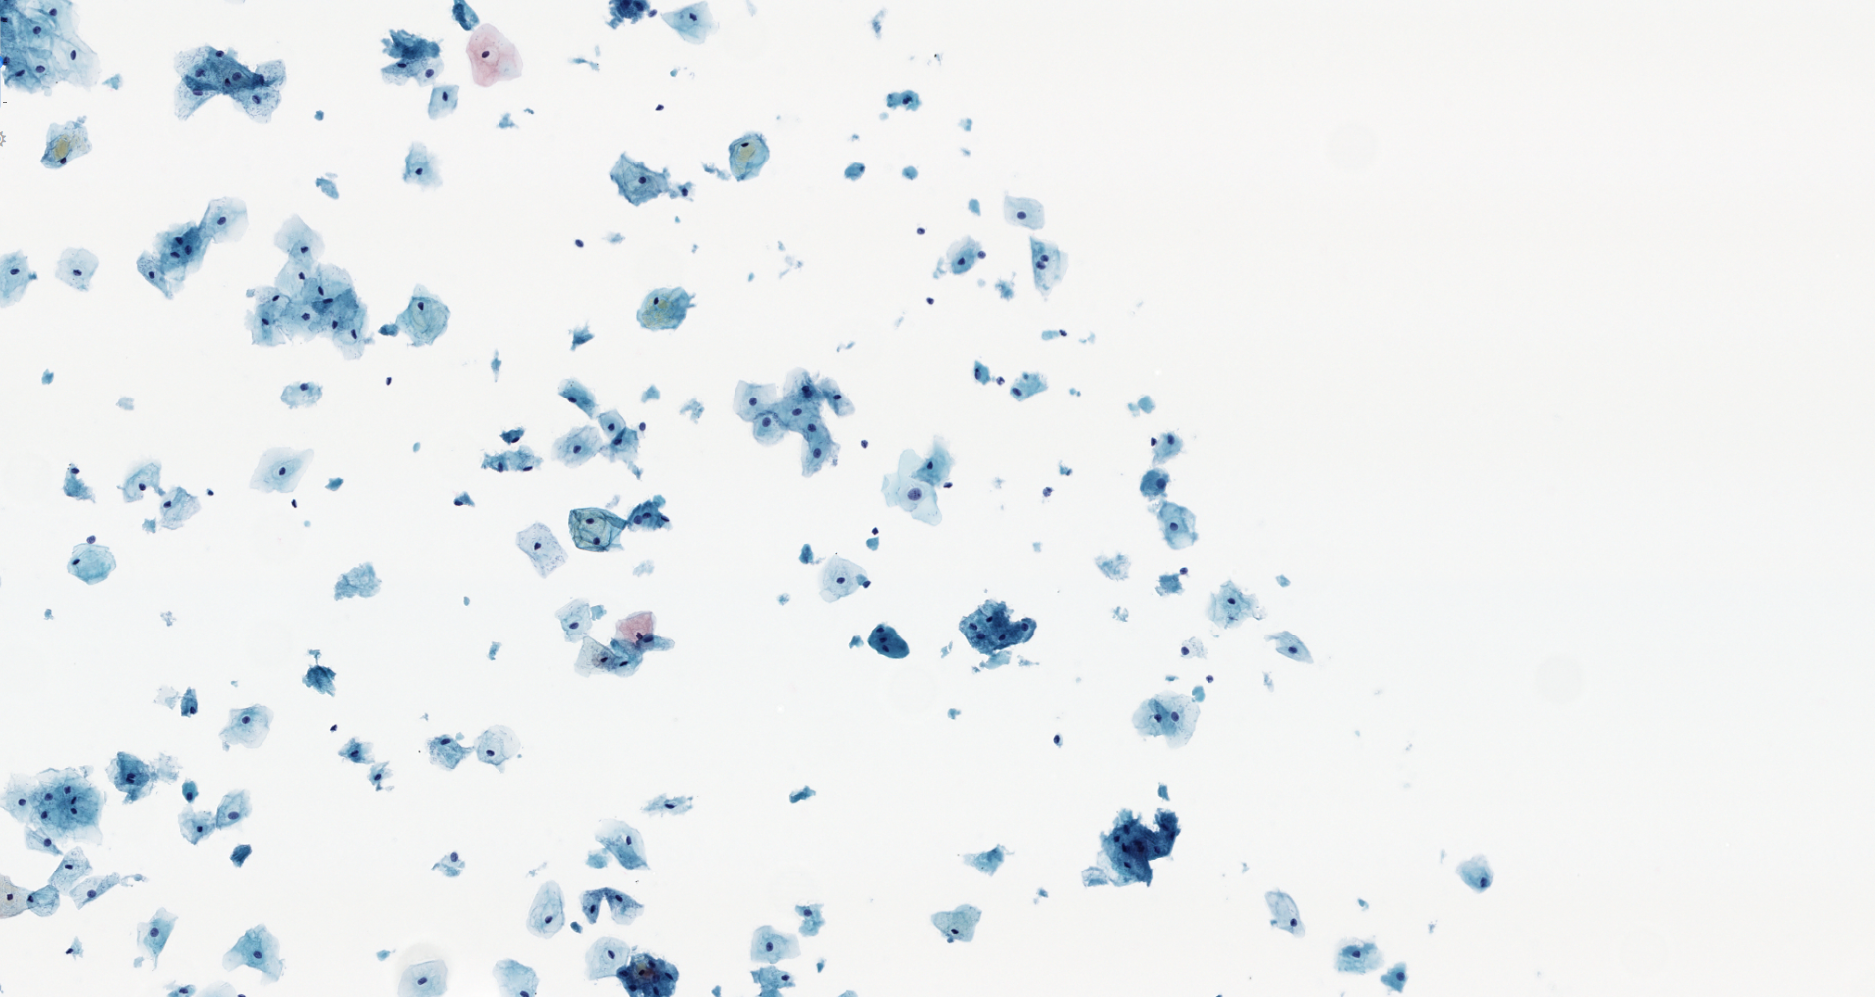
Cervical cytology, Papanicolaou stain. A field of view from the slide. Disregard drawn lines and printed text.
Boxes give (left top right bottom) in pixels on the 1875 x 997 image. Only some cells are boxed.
- (236 420 336 525): superficial squamous cell(s)
- (456 16 540 101): superficial squamous cell(s)
- (715 343 874 508): intermediate squamous cell(s)